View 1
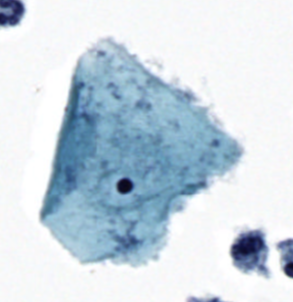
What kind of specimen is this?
Cervical Pap test under the microscope.
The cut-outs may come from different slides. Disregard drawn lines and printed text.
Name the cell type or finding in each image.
This shows superficial squamous cell(s).
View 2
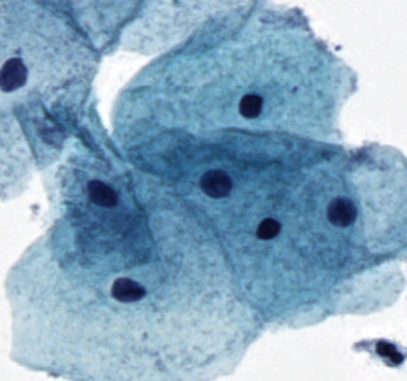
Superficial squamous cell(s).
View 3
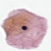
Interpretation: superficial squamous cell(s).